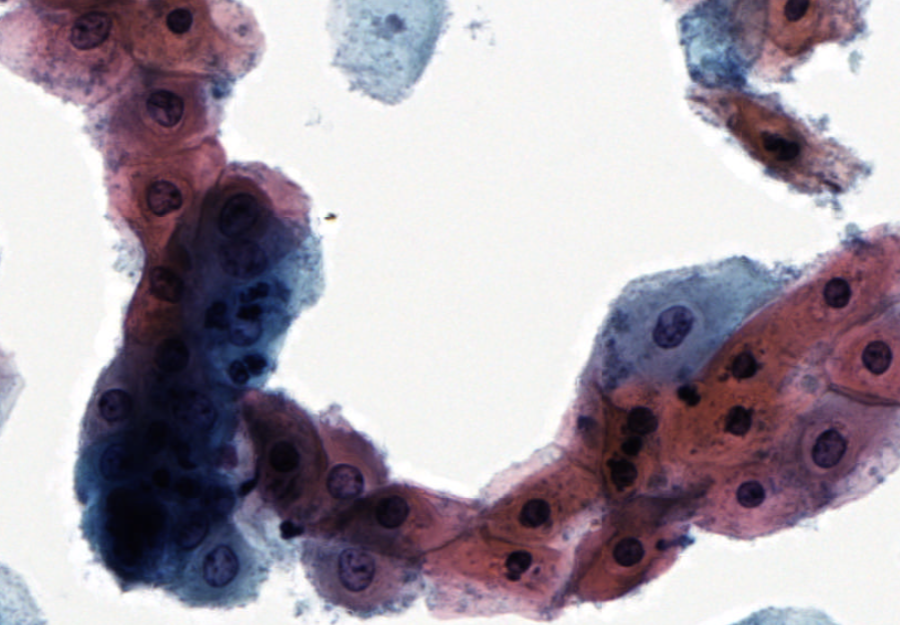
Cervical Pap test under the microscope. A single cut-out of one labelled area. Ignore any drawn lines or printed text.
Interpretation: Gardnerella vaginalis (shift in flora suggestive of bacterial vaginosis).